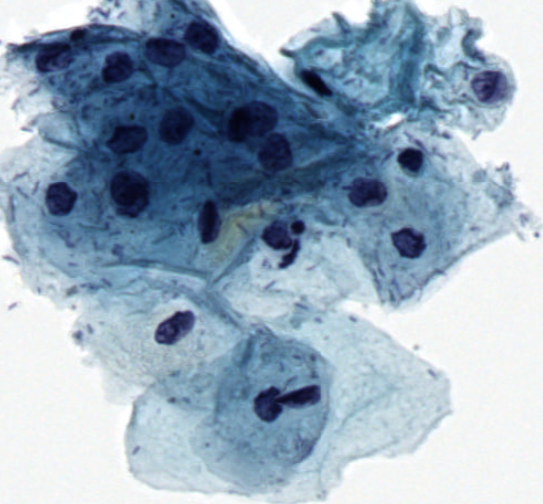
Papanicolaou-stained cervical cytology.
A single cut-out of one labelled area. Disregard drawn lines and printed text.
Seen here: intermediate squamous cell(s) (category: normal cellular component).